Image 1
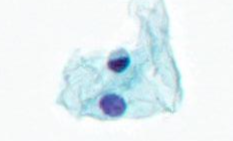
Gynecologic cytology (Pap test).
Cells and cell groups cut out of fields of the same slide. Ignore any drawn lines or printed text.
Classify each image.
Intermediate squamous cell(s). Category: normal cellular component.
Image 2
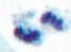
This shows neutrophil(s).
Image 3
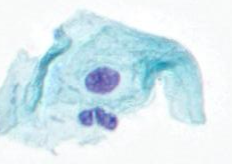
The finding here is intermediate squamous cell(s).
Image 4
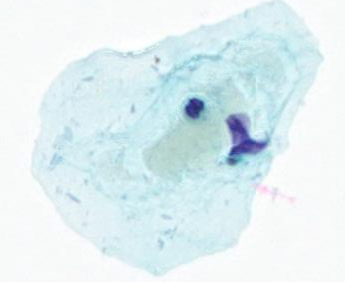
Seen here: superficial squamous cell(s) (category: normal cellular component).
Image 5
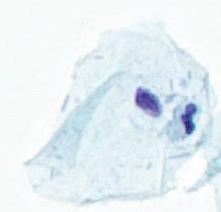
This shows intermediate squamous cell(s).